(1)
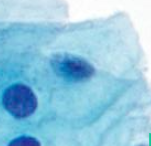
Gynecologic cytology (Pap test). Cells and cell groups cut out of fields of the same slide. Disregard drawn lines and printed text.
Seen here: Trichomonas vaginalis (category: organism).
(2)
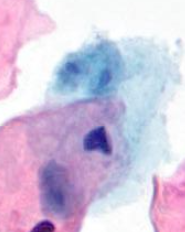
Seen here: Trichomonas vaginalis (category: organism).
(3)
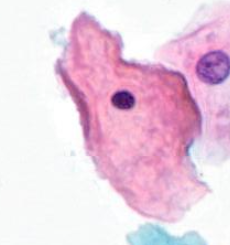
Interpretation: superficial squamous cell(s).
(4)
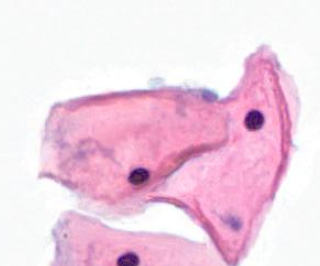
This shows superficial squamous cell(s).